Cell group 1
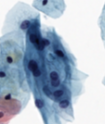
Cervical cytology, Papanicolaou stain.
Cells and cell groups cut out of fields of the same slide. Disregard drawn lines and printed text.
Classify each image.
Atypical squamous cells of undetermined significance (ASC-US). Category: epithelial cell abnormality, squamous.
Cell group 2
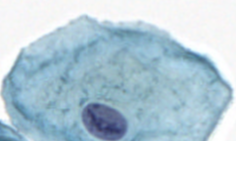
Seen here: intermediate squamous cell(s) (category: normal cellular component).
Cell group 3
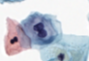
Low-grade squamous intraepithelial lesion (LSIL).
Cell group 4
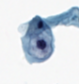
The finding here is low-grade squamous intraepithelial lesion (LSIL).